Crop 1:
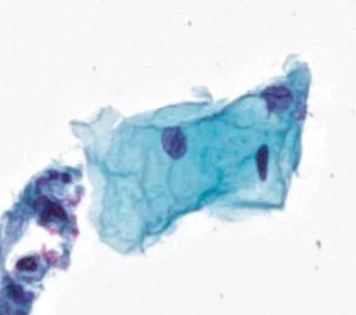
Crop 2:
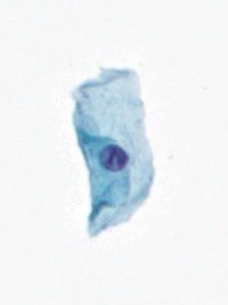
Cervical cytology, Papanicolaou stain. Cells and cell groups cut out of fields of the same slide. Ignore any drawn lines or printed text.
Crop 1: intermediate squamous cell(s)
Crop 2: intermediate squamous cell(s)